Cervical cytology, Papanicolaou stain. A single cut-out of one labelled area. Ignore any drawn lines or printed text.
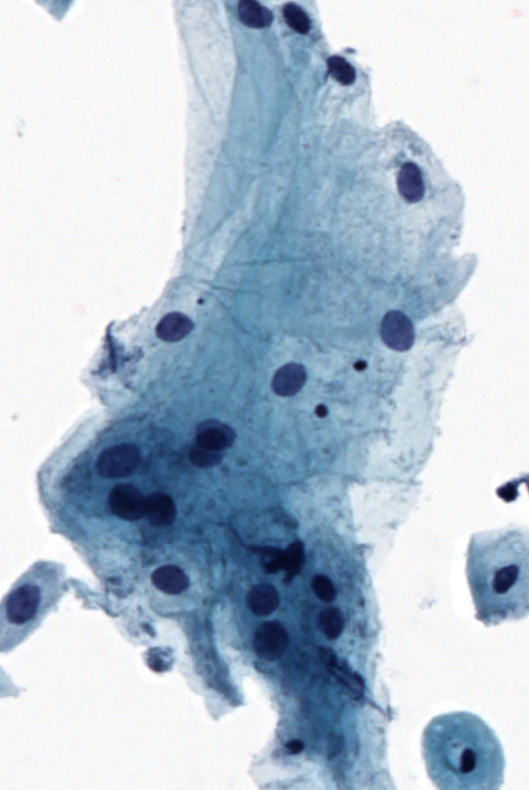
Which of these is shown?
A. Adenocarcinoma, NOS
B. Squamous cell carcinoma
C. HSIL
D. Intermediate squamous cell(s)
D. Intermediate squamous cell(s)